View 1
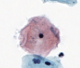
Cervical cytology, Papanicolaou stain.
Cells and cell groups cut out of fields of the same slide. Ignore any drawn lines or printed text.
{"finding": "superficial squamous cell(s)", "category": "normal cellular component"}
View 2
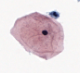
{"finding": "superficial squamous cell(s)", "category": "normal cellular component"}
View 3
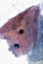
{"finding": "superficial squamous cell(s)", "category": "normal cellular component"}